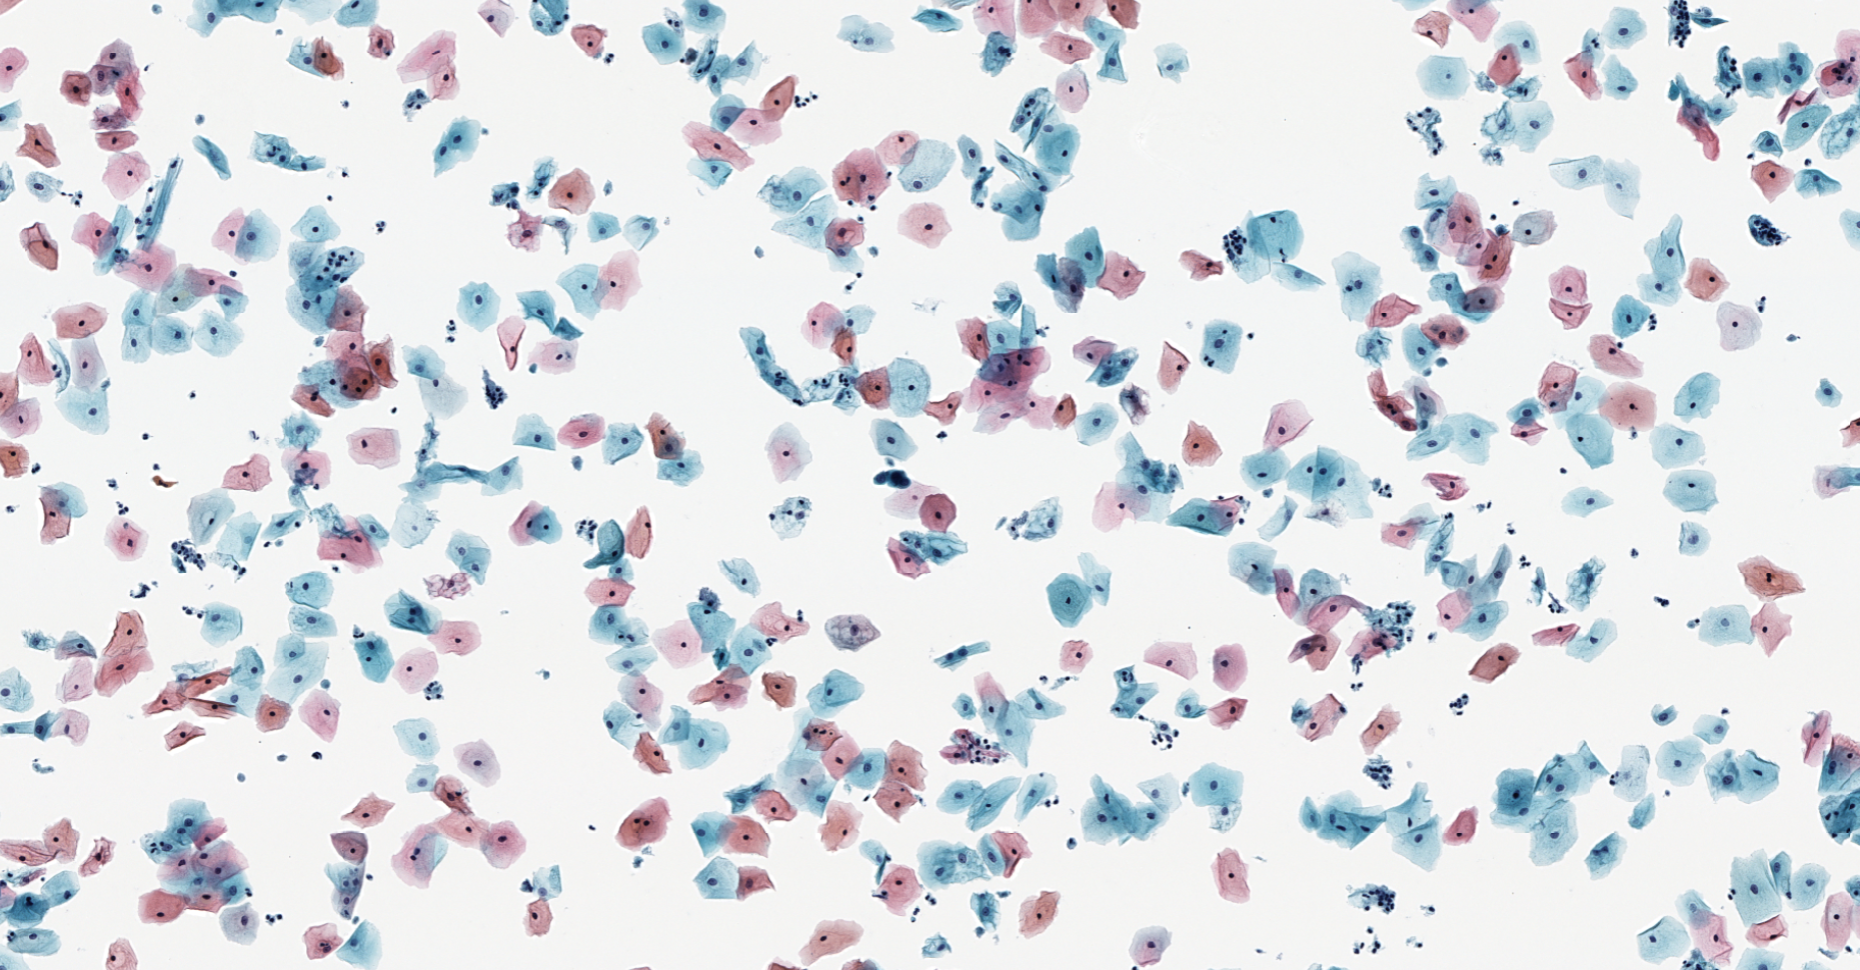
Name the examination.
Pap test, light microscopy.
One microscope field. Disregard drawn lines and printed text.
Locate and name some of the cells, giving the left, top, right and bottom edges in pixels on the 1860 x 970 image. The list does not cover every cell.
Squamous metaplasia at left=853, top=414, right=975, bottom=545